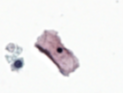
Papanicolaou-stained cervical cytology.
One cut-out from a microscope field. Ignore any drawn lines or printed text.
Read as superficial squamous cell(s).